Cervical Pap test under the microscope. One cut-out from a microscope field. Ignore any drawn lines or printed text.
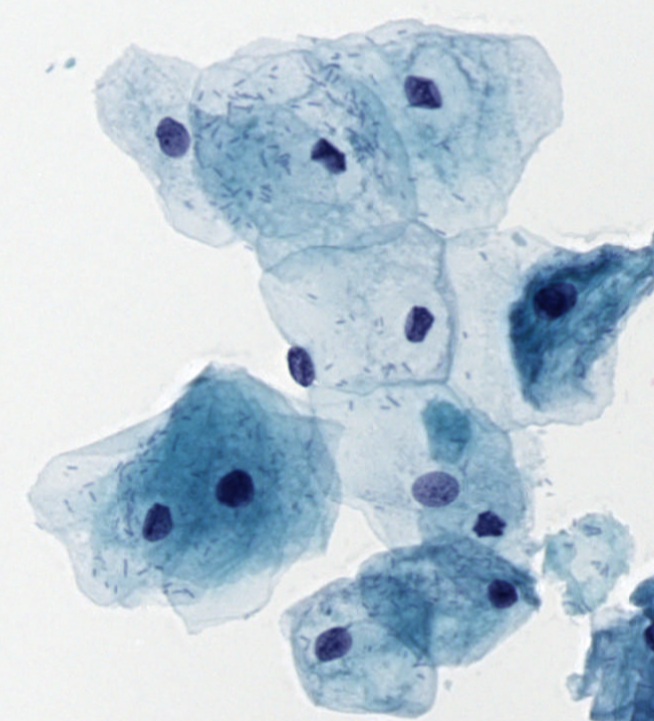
Seen here: intermediate squamous cell(s) (category: normal cellular component).